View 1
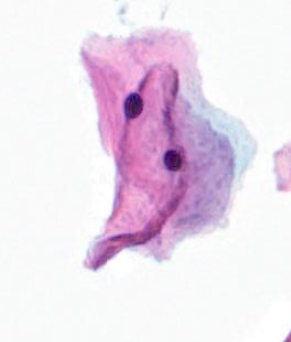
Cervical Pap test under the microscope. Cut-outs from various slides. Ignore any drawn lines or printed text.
The finding here is superficial squamous cell(s).
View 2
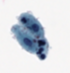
Squamous metaplasia.
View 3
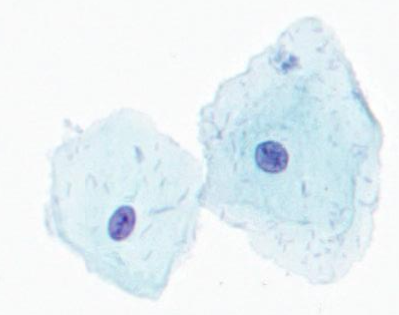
This shows intermediate squamous cell(s).
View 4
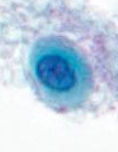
Read as squamous metaplasia.
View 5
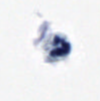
Neutrophil(s).
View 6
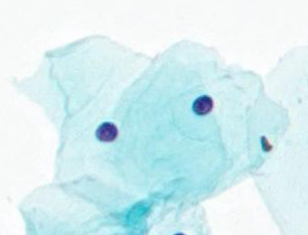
Interpretation: superficial squamous cell(s).
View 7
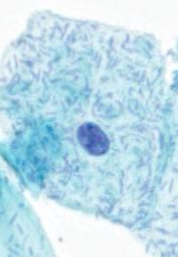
Intermediate squamous cell(s). Category: normal cellular component.
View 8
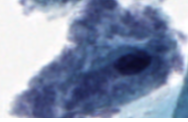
Seen here: shift in flora suggestive of bacterial vaginosis (category: organism).